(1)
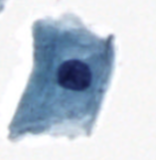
Gynecologic cytology (Pap test).
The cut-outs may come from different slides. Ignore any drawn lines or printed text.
{"finding": "ASC-US", "category": "epithelial cell abnormality, squamous"}
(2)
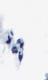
{"finding": "neutrophil(s)"}
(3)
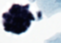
{"finding": "neutrophil(s)"}
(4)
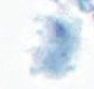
{"finding": "Trichomonas vaginalis", "category": "organism"}